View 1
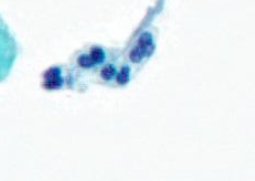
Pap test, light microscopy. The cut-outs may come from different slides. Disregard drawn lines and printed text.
{"finding": "neutrophil(s)"}
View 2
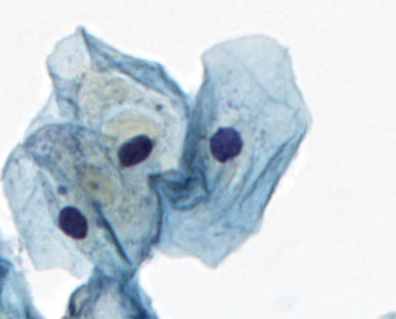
{"finding": "intermediate squamous cell(s)", "category": "normal cellular component"}